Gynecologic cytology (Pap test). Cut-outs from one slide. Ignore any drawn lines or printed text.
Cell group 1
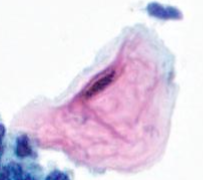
Superficial squamous cell(s).
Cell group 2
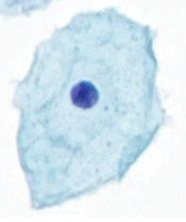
This shows intermediate squamous cell(s).
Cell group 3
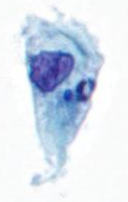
This shows LSIL.
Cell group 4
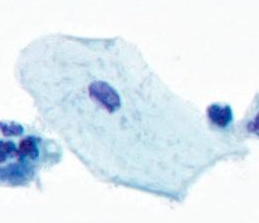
Interpretation: intermediate squamous cell(s).
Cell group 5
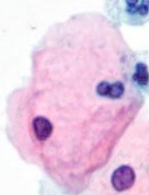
The finding here is superficial squamous cell(s).